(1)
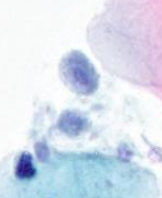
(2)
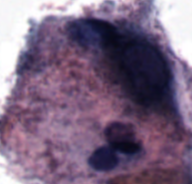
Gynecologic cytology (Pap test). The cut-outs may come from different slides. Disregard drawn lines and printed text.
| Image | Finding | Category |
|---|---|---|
| 1 | Trichomonas vaginalis | organism |
| 2 | Gardnerella vaginalis (shift in flora suggestive of bacterial vaginosis) | organism |